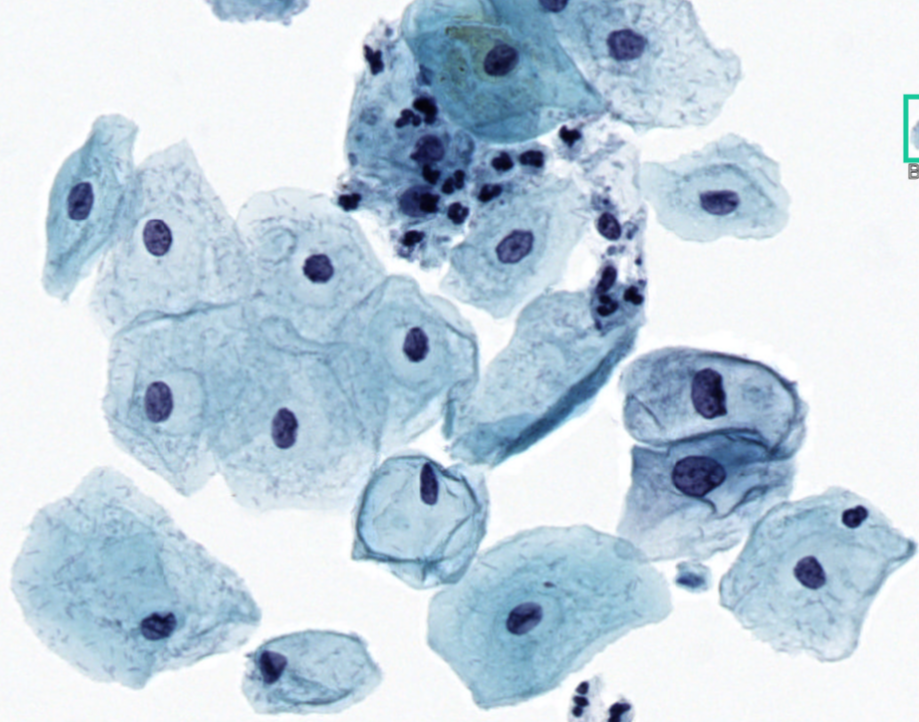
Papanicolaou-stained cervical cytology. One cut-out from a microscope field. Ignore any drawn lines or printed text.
Read as intermediate squamous cell(s).